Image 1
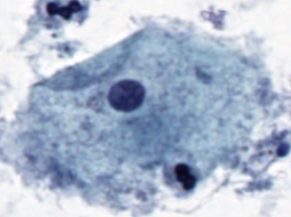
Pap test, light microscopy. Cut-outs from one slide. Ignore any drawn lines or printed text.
Gardnerella vaginalis (shift in flora suggestive of bacterial vaginosis).
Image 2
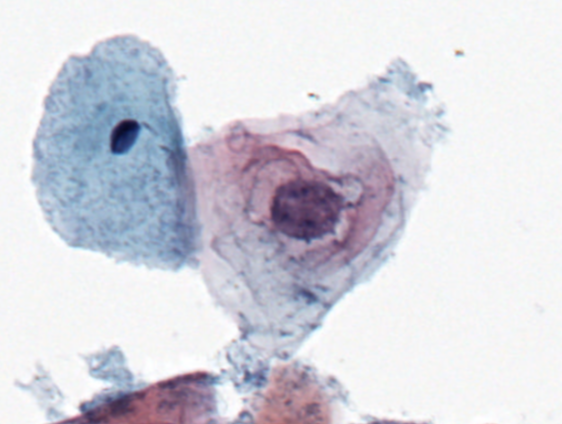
Atypical squamous cells of undetermined significance (ASC-US). Category: epithelial cell abnormality, squamous.
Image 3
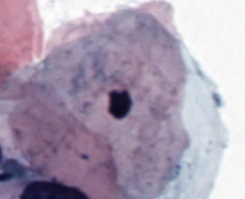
Interpretation: Gardnerella vaginalis (shift in flora suggestive of bacterial vaginosis).